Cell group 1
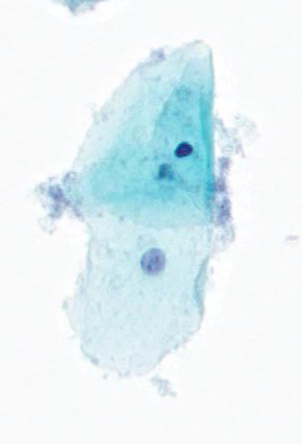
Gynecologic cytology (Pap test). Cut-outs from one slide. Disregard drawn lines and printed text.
Superficial squamous cell(s). Category: normal cellular component.
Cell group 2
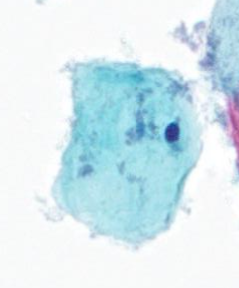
Superficial squamous cell(s).